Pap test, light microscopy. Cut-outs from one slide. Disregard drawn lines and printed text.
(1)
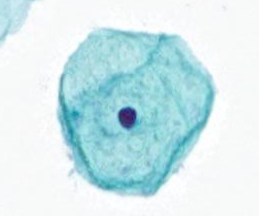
Finding: superficial squamous cell(s)
Category: normal cellular component
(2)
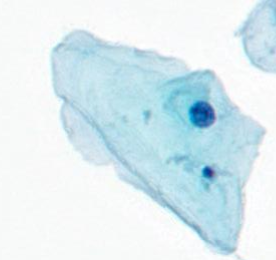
Finding: intermediate squamous cell(s)
Category: normal cellular component